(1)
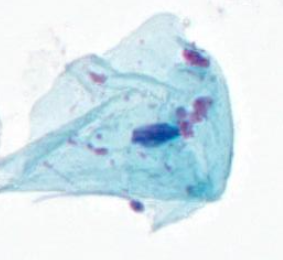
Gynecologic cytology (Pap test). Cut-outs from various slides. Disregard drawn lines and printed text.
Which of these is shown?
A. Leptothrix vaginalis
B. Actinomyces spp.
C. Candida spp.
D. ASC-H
C. Candida spp.
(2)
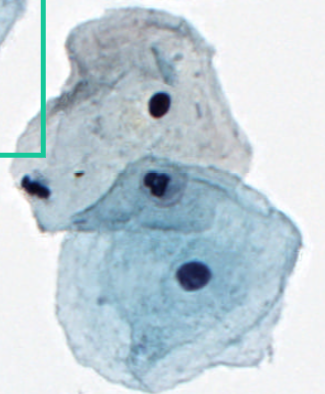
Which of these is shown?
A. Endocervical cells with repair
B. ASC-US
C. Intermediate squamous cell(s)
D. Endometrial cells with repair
C. Intermediate squamous cell(s)
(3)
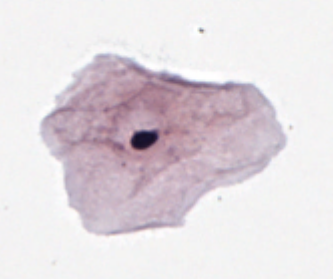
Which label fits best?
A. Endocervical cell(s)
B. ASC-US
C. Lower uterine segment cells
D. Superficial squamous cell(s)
D. Superficial squamous cell(s)